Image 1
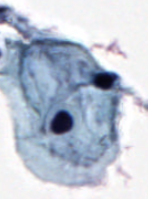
Gynecologic cytology (Pap test).
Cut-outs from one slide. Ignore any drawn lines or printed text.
Finding: intermediate squamous cell(s)
Category: normal cellular component
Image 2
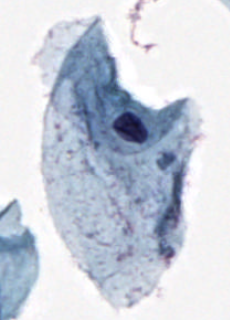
Finding: intermediate squamous cell(s)
Category: normal cellular component